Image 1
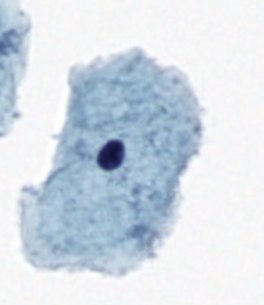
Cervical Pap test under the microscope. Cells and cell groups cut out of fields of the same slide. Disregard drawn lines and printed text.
Superficial squamous cell(s). Category: normal cellular component.
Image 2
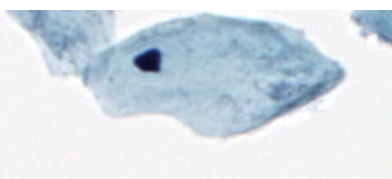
This shows superficial squamous cell(s).
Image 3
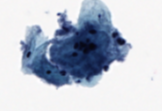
Gardnerella vaginalis. Category: organism.
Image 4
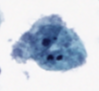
Gardnerella vaginalis. Category: organism.